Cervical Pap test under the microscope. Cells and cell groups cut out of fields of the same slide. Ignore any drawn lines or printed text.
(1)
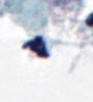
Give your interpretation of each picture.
Interpretation: neutrophil(s).
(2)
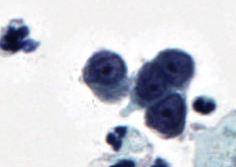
Atypical glandular cells, favor neoplastic.
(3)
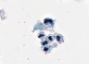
Interpretation: neutrophil(s).
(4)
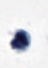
Neutrophil(s).
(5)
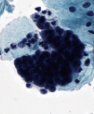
The finding here is endometrial cells.
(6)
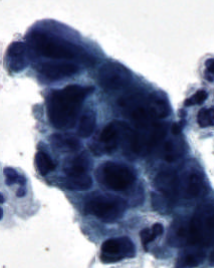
Seen here: atypical glandular cells, favor neoplastic (category: epithelial cell abnormality, glandular).
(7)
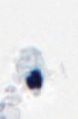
This shows neutrophil(s).
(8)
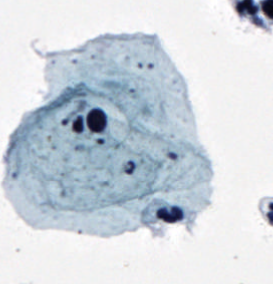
Intermediate squamous cell(s).